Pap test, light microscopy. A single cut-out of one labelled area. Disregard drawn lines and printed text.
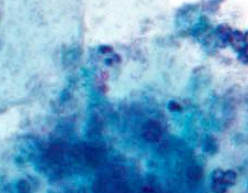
This shows Gardnerella vaginalis (shift in flora suggestive of bacterial vaginosis).